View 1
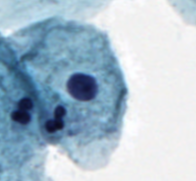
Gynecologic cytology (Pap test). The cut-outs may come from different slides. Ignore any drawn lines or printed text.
Finding: intermediate squamous cell(s)
Category: normal cellular component
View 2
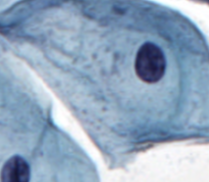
Finding: intermediate squamous cell(s)
Category: normal cellular component
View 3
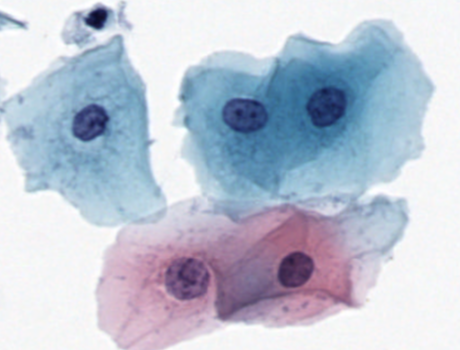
Finding: intermediate squamous cell(s)
Category: normal cellular component
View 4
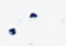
Finding: neutrophil(s)
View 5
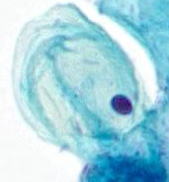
Finding: superficial squamous cell(s)
Category: normal cellular component
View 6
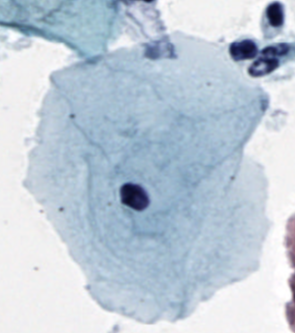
Finding: superficial squamous cell(s)
Category: normal cellular component
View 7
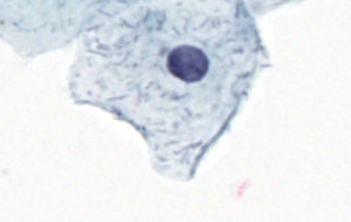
Finding: intermediate squamous cell(s)
Category: normal cellular component
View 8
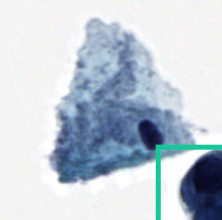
Finding: Gardnerella vaginalis
Category: organism